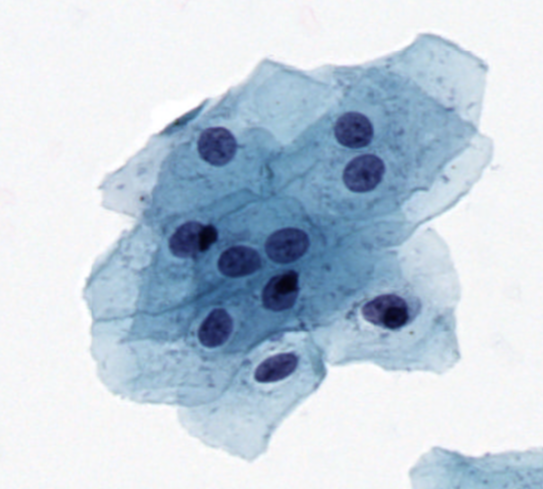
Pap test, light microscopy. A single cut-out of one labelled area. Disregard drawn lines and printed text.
Finding: intermediate squamous cell(s)
Category: normal cellular component